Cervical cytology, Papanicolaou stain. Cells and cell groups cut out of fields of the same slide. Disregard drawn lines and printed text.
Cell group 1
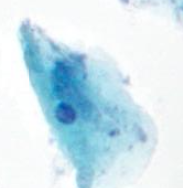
{"finding": "superficial squamous cell(s)", "category": "normal cellular component"}
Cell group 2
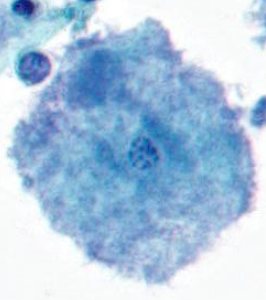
{"finding": "Gardnerella vaginalis", "category": "organism"}
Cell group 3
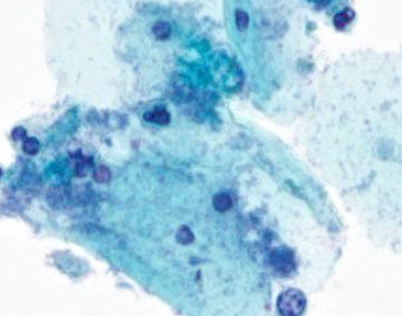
{"finding": "Gardnerella vaginalis", "category": "organism"}
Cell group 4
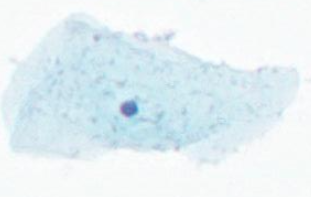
{"finding": "superficial squamous cell(s)", "category": "normal cellular component"}